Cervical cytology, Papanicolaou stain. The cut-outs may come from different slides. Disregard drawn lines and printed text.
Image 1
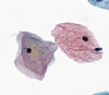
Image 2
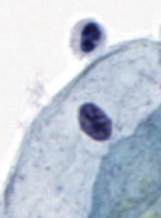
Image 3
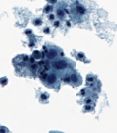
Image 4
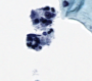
Image 1: superficial squamous cell(s)
Image 2: intermediate squamous cell(s)
Image 3: parabasal cell(s)
Image 4: neutrophil(s)